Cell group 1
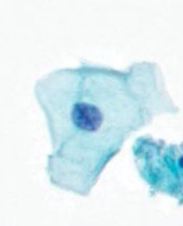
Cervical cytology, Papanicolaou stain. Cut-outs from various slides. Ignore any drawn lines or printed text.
Seen here: intermediate squamous cell(s) (category: normal cellular component).
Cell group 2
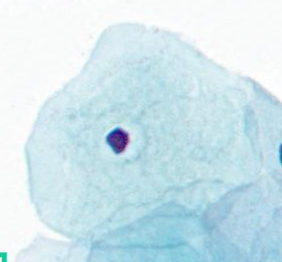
Superficial squamous cell(s). Category: normal cellular component.
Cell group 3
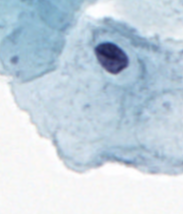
Intermediate squamous cell(s). Category: normal cellular component.